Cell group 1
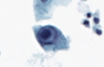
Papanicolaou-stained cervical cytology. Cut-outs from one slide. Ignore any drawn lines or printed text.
Interpretation: ASC-US.
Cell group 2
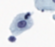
Parabasal cell(s). Category: normal cellular component.